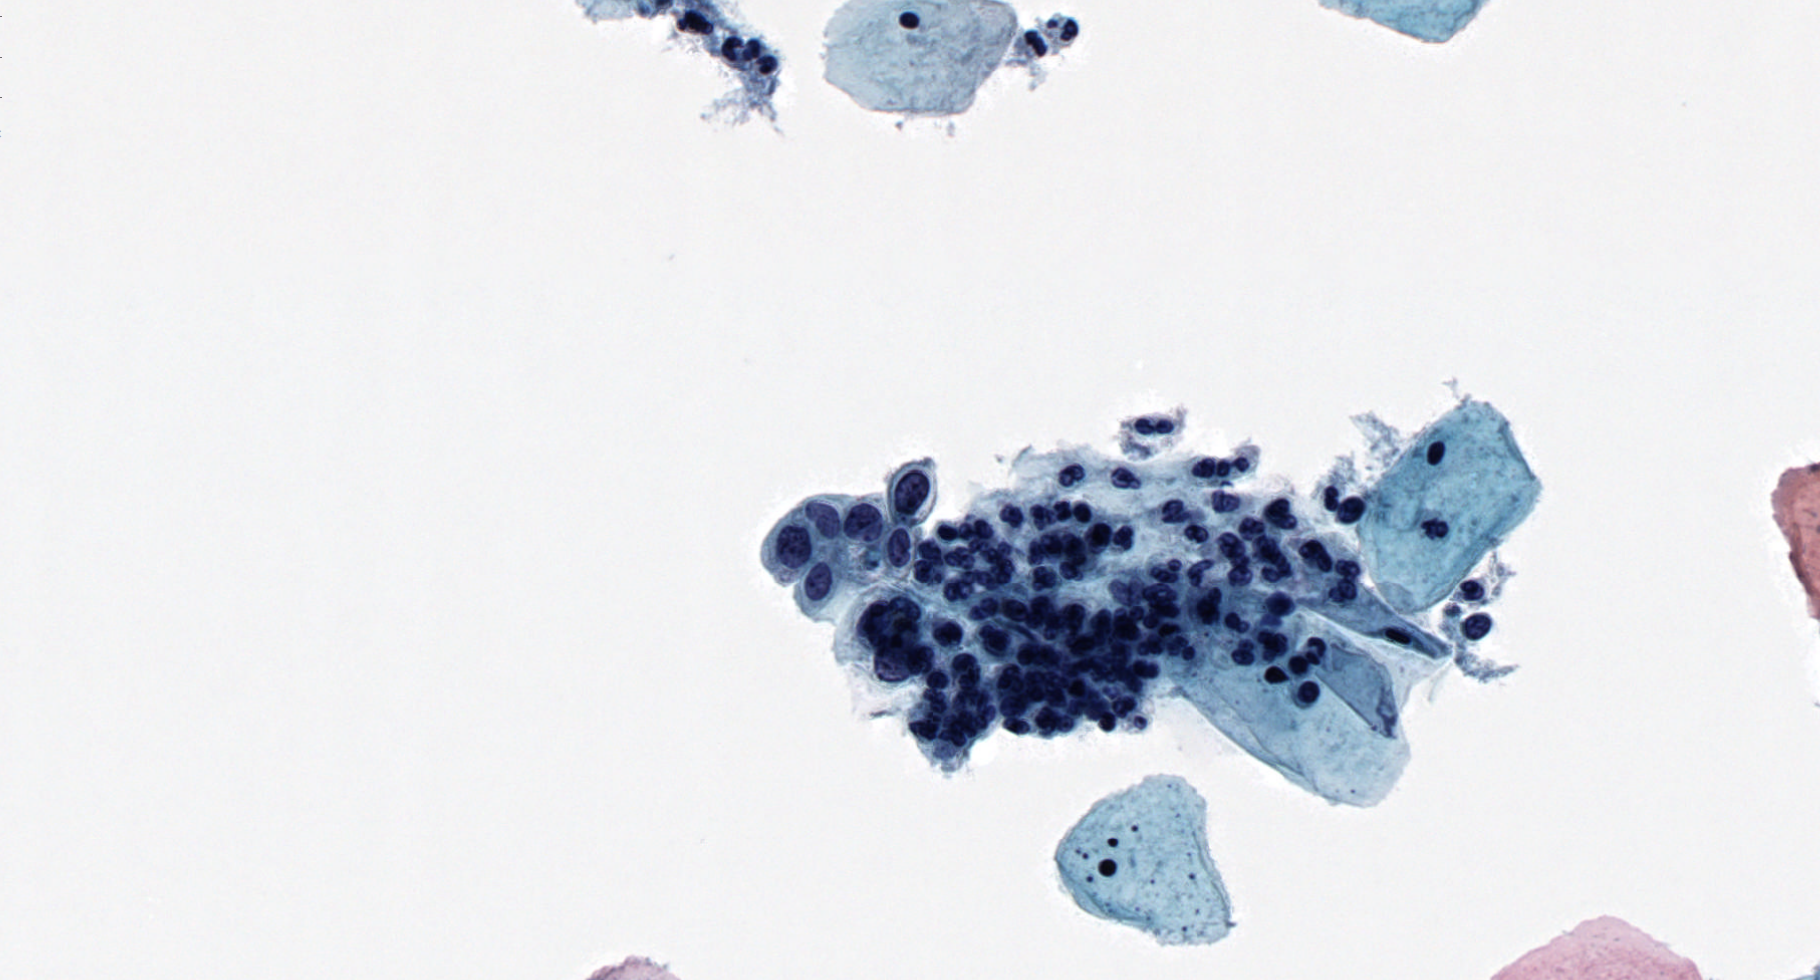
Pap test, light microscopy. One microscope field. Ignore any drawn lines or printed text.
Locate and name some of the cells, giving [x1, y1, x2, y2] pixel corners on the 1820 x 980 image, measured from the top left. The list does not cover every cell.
1. Superficial squamous cell(s): [815, 6, 1049, 166]
2. Superficial squamous cell(s): [1052, 789, 1263, 946]
3. Superficial squamous cell(s): [1344, 377, 1553, 609]